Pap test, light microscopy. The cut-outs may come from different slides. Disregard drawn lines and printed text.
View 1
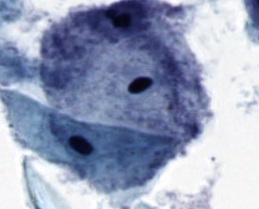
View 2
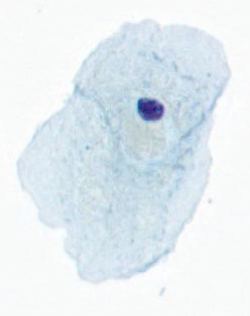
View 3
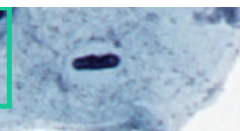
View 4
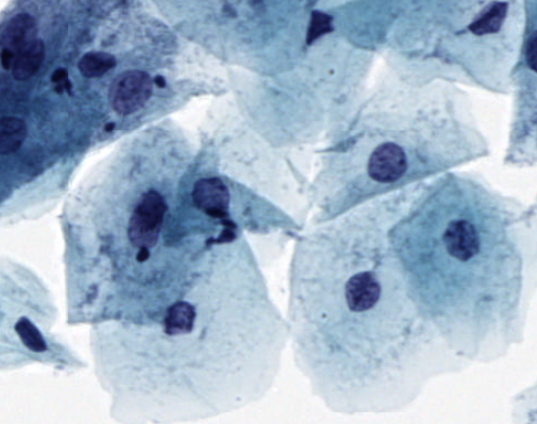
View 1: Gardnerella vaginalis
View 2: intermediate squamous cell(s)
View 3: superficial squamous cell(s)
View 4: intermediate squamous cell(s)